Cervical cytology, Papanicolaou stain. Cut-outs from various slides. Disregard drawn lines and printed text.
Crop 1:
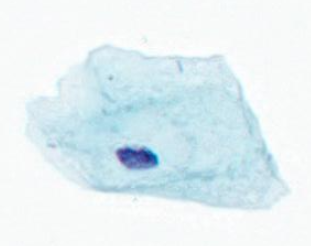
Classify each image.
Superficial squamous cell(s). Category: normal cellular component.
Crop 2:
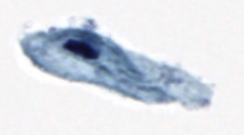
Read as superficial squamous cell(s).
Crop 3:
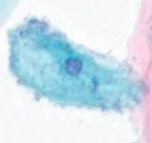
This shows Gardnerella vaginalis (shift in flora suggestive of bacterial vaginosis).